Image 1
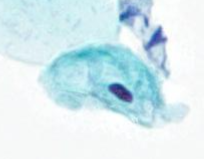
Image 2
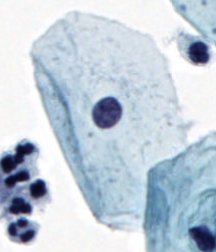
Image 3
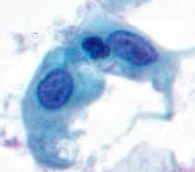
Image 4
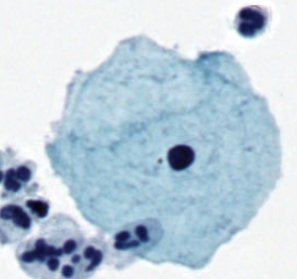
Cervical Pap test under the microscope.
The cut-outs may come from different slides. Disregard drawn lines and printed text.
Image 1: superficial squamous cell(s)
Image 2: intermediate squamous cell(s)
Image 3: ASC-H
Image 4: superficial squamous cell(s)